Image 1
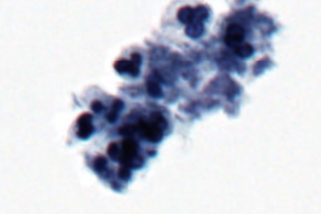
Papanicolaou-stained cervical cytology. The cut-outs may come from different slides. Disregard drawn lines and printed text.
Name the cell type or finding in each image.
The finding here is neutrophil(s).
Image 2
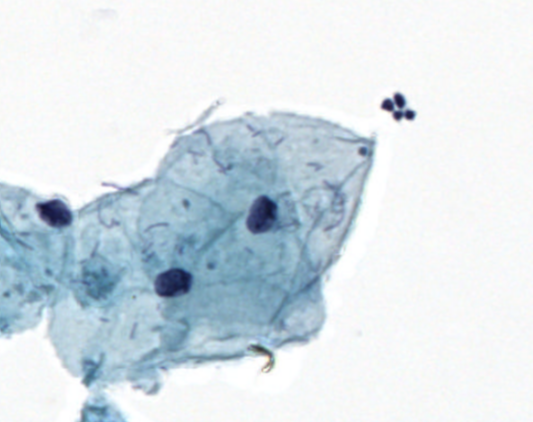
Intermediate squamous cell(s). Category: normal cellular component.
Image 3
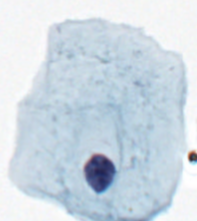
Interpretation: intermediate squamous cell(s).
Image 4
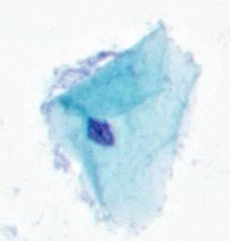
Seen here: intermediate squamous cell(s) (category: normal cellular component).
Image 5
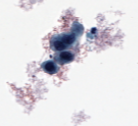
This shows high-grade squamous intraepithelial lesion (HSIL).
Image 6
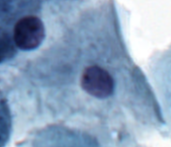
Seen here: intermediate squamous cell(s) (category: normal cellular component).
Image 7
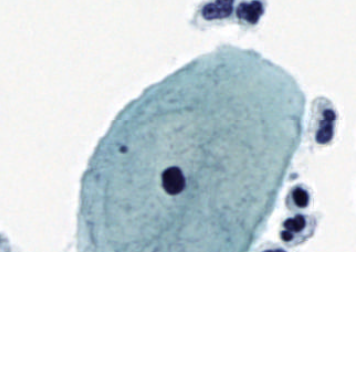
Read as superficial squamous cell(s).
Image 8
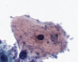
Read as superficial squamous cell(s).